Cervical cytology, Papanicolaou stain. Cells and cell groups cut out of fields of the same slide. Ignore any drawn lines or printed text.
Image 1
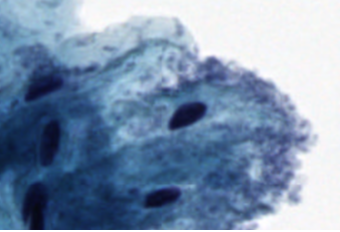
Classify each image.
This shows Gardnerella vaginalis (shift in flora suggestive of bacterial vaginosis).
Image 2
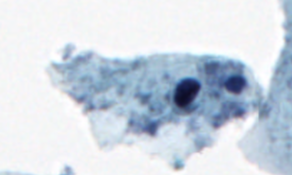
Superficial squamous cell(s). Category: normal cellular component.
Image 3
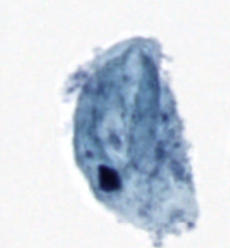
Gardnerella vaginalis (shift in flora suggestive of bacterial vaginosis). Category: organism.